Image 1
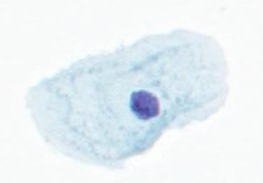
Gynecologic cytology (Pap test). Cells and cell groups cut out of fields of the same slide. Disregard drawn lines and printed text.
{"finding": "intermediate squamous cell(s)", "category": "normal cellular component"}
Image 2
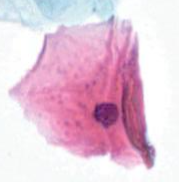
{"finding": "superficial squamous cell(s)", "category": "normal cellular component"}
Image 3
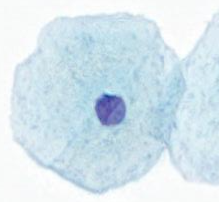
{"finding": "intermediate squamous cell(s)", "category": "normal cellular component"}
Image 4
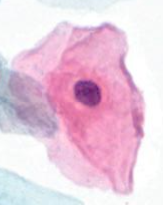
{"finding": "superficial squamous cell(s)", "category": "normal cellular component"}
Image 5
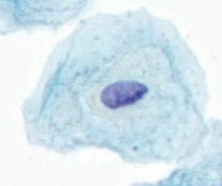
{"finding": "intermediate squamous cell(s)", "category": "normal cellular component"}